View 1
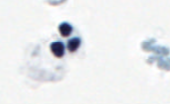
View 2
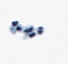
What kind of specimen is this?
Pap test, light microscopy.
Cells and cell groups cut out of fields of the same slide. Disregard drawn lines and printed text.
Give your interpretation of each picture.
View 1: polymorphonuclear neutrophil(s)
View 2: polymorphonuclear neutrophil(s)